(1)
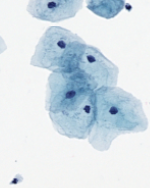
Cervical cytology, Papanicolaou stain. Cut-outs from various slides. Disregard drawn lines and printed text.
Intermediate squamous cell(s). Category: normal cellular component.
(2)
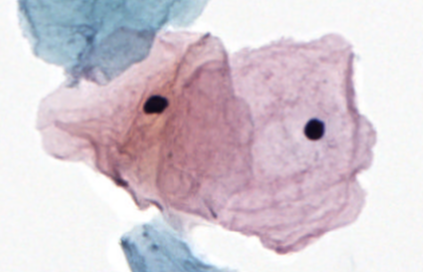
Interpretation: superficial squamous cell(s).
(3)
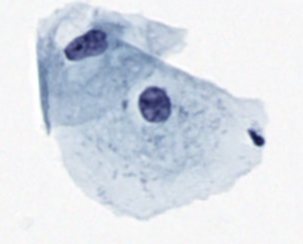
Intermediate squamous cell(s).
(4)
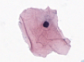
Interpretation: superficial squamous cell(s).
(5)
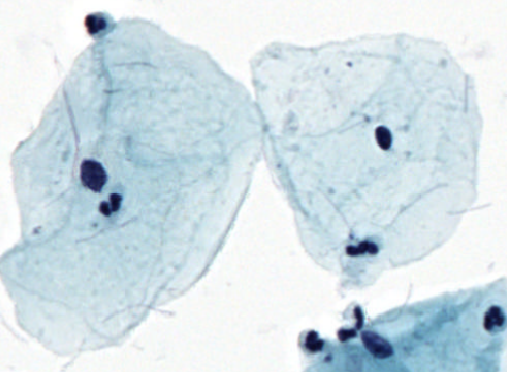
The finding here is superficial squamous cell(s).
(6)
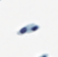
The finding here is endocervical glandular cell(s).